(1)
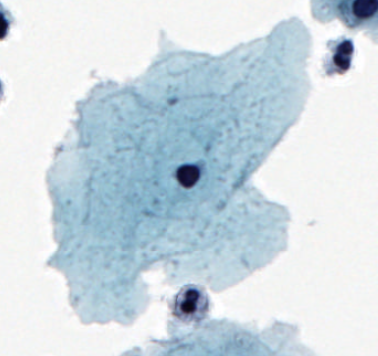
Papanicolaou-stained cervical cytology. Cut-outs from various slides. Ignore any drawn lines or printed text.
Finding: superficial squamous cell(s)
Category: normal cellular component
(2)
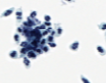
Finding: neutrophil(s)
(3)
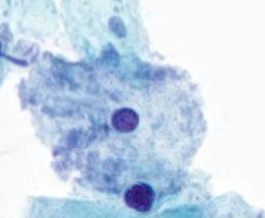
Finding: Gardnerella vaginalis (shift in flora suggestive of bacterial vaginosis)
Category: organism
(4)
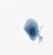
Finding: parabasal cell(s)
Category: normal cellular component